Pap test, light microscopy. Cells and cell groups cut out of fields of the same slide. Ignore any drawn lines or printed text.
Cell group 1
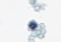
Finding: neutrophil(s)
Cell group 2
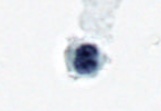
Finding: neutrophil(s)
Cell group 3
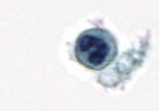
Finding: neutrophil(s)